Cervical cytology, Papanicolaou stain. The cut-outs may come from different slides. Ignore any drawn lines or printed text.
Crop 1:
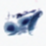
Squamous metaplasia.
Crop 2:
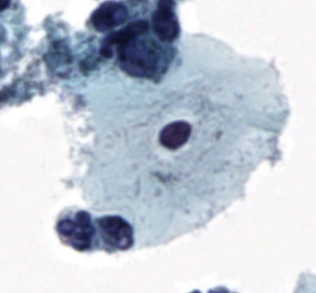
The finding here is superficial squamous cell(s).
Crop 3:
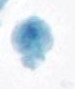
Seen here: Trichomonas vaginalis (category: organism).
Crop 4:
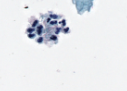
Interpretation: polymorphonuclear neutrophil(s).
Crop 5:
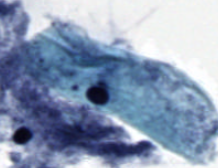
Interpretation: superficial squamous cell(s).
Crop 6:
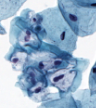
This shows low-grade squamous intraepithelial lesion (LSIL).